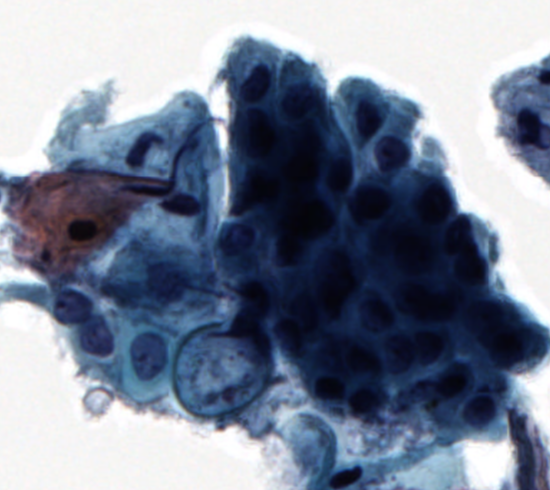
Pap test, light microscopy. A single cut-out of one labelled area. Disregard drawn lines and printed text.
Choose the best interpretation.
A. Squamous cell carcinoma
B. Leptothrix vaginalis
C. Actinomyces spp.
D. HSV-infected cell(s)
D. HSV-infected cell(s)